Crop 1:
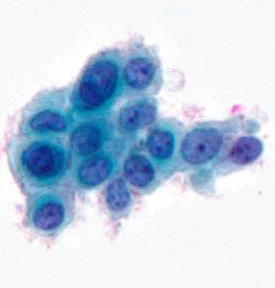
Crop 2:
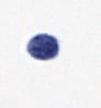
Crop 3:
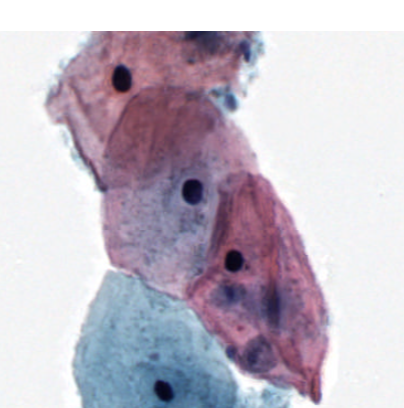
Cervical cytology, Papanicolaou stain.
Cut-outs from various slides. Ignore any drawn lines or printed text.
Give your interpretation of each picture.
Crop 1: high-grade squamous intraepithelial lesion (HSIL)
Crop 2: lymphocyte(s)
Crop 3: shift in flora suggestive of bacterial vaginosis